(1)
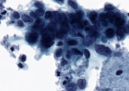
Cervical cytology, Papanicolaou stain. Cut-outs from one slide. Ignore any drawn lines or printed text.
Seen here: high-grade squamous intraepithelial lesion (HSIL) (category: epithelial cell abnormality, squamous).
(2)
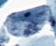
Gardnerella vaginalis (shift in flora suggestive of bacterial vaginosis). Category: organism.
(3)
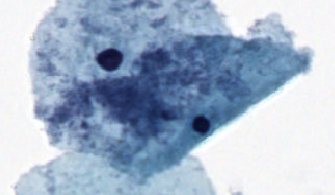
Gardnerella vaginalis (shift in flora suggestive of bacterial vaginosis).
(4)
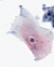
Squamous cell(s) with a perinuclear halo.
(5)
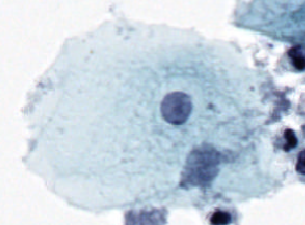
This shows intermediate squamous cell(s).